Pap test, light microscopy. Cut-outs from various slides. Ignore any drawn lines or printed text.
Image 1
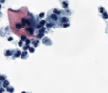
{"finding": "Trichomonas vaginalis", "category": "organism"}
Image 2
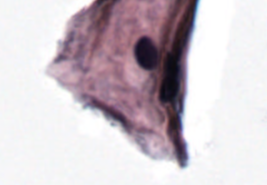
{"finding": "superficial squamous cell(s)", "category": "normal cellular component"}
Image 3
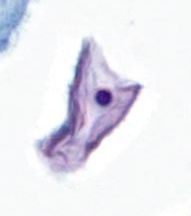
{"finding": "superficial squamous cell(s)", "category": "normal cellular component"}
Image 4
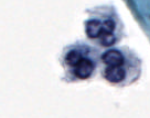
{"finding": "neutrophil(s)"}
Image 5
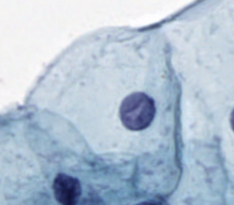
{"finding": "intermediate squamous cell(s)", "category": "normal cellular component"}